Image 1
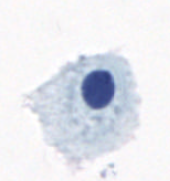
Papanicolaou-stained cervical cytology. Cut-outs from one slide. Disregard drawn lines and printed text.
Finding: intermediate squamous cell(s)
Category: normal cellular component
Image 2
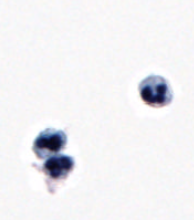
Finding: polymorphonuclear neutrophil(s)
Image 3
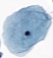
Finding: superficial squamous cell(s)
Category: normal cellular component
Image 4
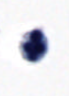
Finding: polymorphonuclear neutrophil(s)
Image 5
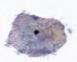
Finding: superficial squamous cell(s)
Category: normal cellular component
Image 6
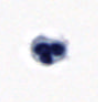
Finding: polymorphonuclear neutrophil(s)